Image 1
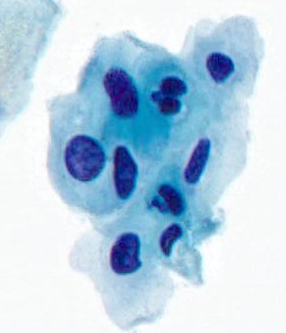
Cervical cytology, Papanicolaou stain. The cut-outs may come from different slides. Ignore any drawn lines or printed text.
Read as LSIL.
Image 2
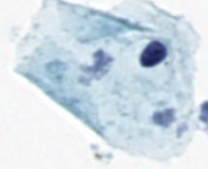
Superficial squamous cell(s).
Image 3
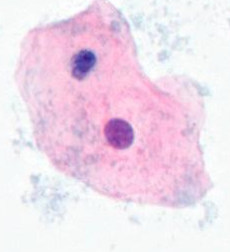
The finding here is superficial squamous cell(s).
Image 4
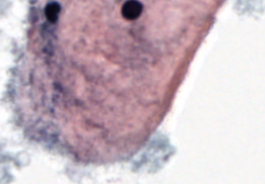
Read as superficial squamous cell(s).
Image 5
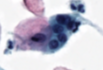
Read as endocervical cell(s).